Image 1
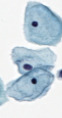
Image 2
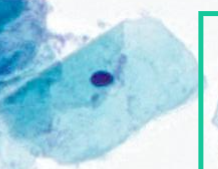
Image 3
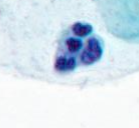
Gynecologic cytology (Pap test).
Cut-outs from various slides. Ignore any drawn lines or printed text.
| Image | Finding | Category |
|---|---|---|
| 1 | intermediate squamous cell(s) | normal cellular component |
| 2 | superficial squamous cell(s) | normal cellular component |
| 3 | neutrophil(s) | - |